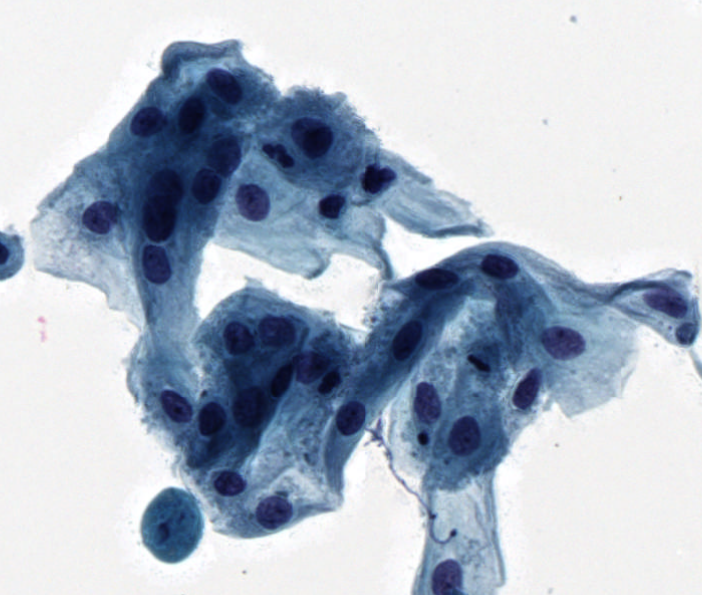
Papanicolaou-stained cervical cytology.
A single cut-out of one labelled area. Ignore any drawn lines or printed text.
Finding: intermediate squamous cell(s)
Category: normal cellular component